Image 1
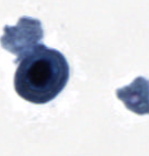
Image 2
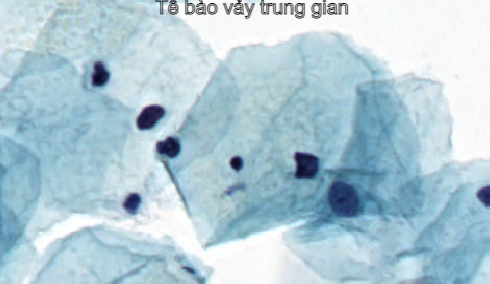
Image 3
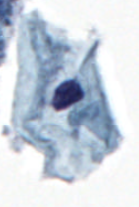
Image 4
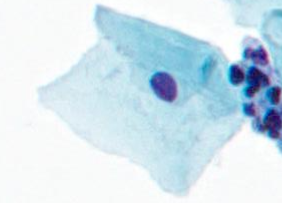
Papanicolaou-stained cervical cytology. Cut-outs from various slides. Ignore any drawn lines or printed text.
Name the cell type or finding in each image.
Image 1: basal cell(s)
Image 2: intermediate squamous cell(s)
Image 3: intermediate squamous cell(s)
Image 4: intermediate squamous cell(s)